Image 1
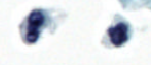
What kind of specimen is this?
Cervical cytology, Papanicolaou stain.
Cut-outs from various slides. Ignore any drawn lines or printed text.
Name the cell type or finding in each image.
Read as polymorphonuclear neutrophil(s).
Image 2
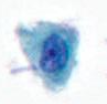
Seen here: squamous metaplasia (category: non-neoplastic finding).
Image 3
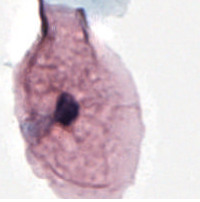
The finding here is superficial squamous cell(s).
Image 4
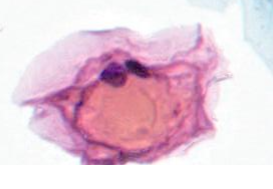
Superficial squamous cell(s).
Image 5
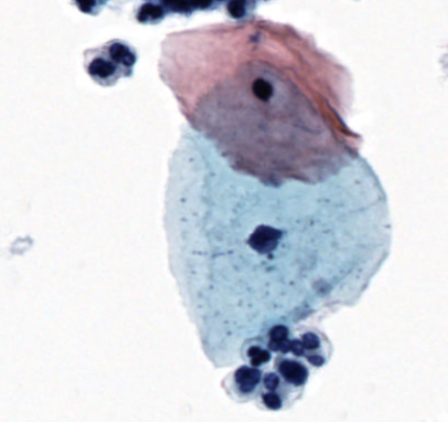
Superficial squamous cell(s).
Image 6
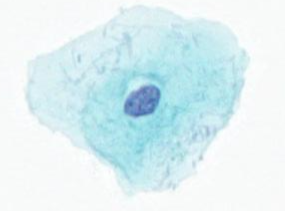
Intermediate squamous cell(s). Category: normal cellular component.
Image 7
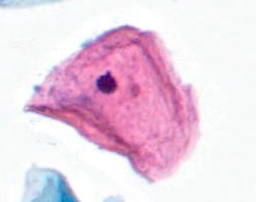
Seen here: superficial squamous cell(s) (category: normal cellular component).
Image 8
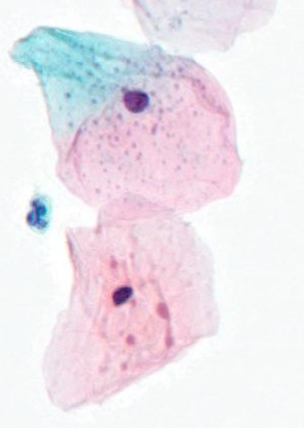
Superficial squamous cell(s). Category: normal cellular component.